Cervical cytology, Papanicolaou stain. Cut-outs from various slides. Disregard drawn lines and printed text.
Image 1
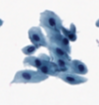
The finding here is squamous metaplasia.
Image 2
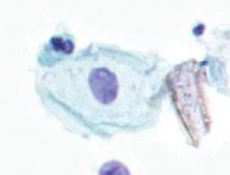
Intermediate squamous cell(s).
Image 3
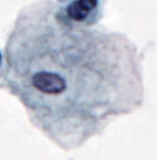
Interpretation: intermediate squamous cell(s).